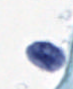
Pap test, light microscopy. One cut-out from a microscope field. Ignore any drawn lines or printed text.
This shows lymphocyte(s).